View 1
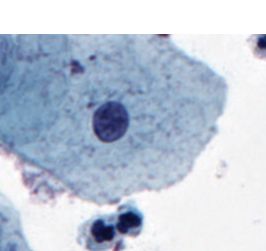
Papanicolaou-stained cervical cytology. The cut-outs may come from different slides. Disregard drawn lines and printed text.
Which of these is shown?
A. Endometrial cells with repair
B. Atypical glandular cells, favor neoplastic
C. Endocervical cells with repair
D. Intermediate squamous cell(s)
D. Intermediate squamous cell(s)
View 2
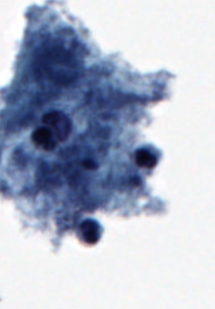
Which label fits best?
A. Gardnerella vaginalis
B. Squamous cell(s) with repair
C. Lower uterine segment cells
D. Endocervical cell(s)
A. Gardnerella vaginalis